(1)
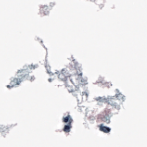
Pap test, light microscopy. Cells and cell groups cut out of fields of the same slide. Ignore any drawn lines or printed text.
Finding: fungal organisms morphologically consistent with Candida spp.
Category: organism
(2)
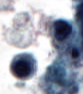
Finding: atypical glandular cells, not otherwise specified (AGC-NOS)
Category: epithelial cell abnormality, glandular
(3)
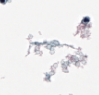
Finding: fungal organisms morphologically consistent with Candida spp.
Category: organism
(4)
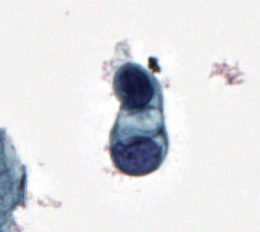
Finding: atypical glandular cells, not otherwise specified (AGC-NOS)
Category: epithelial cell abnormality, glandular
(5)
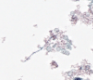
Finding: fungal organisms morphologically consistent with Candida spp.
Category: organism